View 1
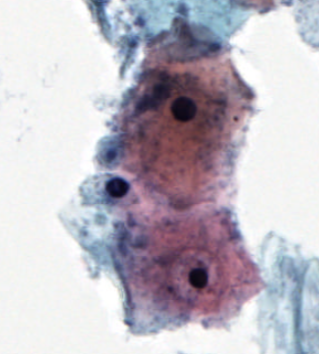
Cervical cytology, Papanicolaou stain.
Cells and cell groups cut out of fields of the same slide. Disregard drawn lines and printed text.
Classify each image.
Shift in flora suggestive of bacterial vaginosis.
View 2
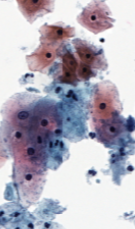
The finding here is shift in flora suggestive of bacterial vaginosis.
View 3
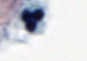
Interpretation: neutrophil(s).
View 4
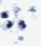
The finding here is neutrophil(s).